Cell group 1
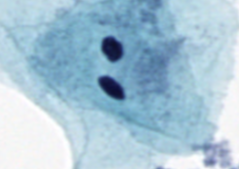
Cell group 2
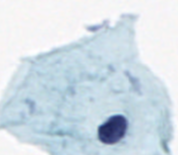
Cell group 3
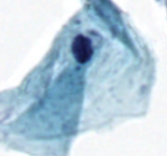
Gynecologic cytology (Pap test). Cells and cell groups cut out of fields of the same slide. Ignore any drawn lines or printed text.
Cell group 1: superficial squamous cell(s)
Cell group 2: superficial squamous cell(s)
Cell group 3: superficial squamous cell(s)